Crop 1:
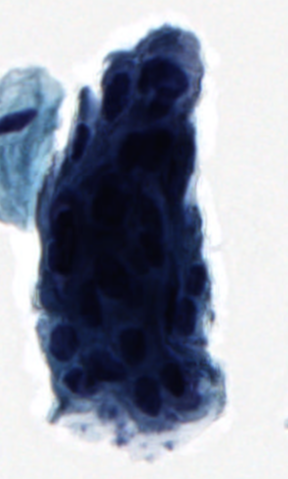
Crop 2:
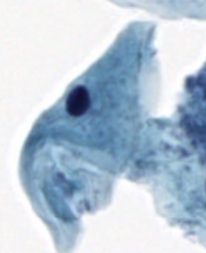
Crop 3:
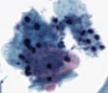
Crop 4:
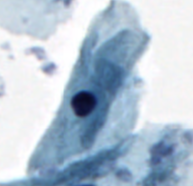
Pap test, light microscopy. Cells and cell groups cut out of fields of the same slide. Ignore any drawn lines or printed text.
Crop 1: endocervical cell(s)
Crop 2: superficial squamous cell(s)
Crop 3: shift in flora suggestive of bacterial vaginosis
Crop 4: superficial squamous cell(s)